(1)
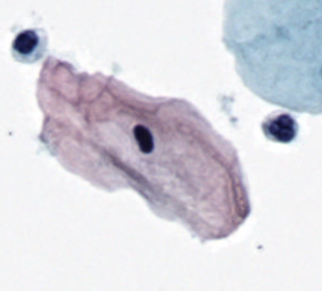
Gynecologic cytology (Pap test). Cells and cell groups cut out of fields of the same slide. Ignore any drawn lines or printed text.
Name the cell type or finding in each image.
Read as superficial squamous cell(s).
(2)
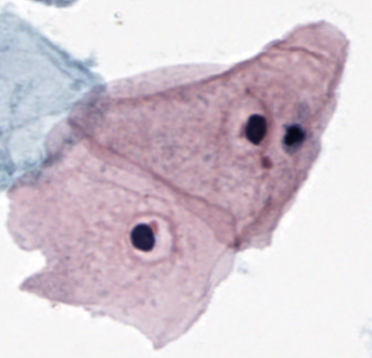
Interpretation: superficial squamous cell(s).
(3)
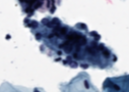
The finding here is endocervical glandular cell(s).
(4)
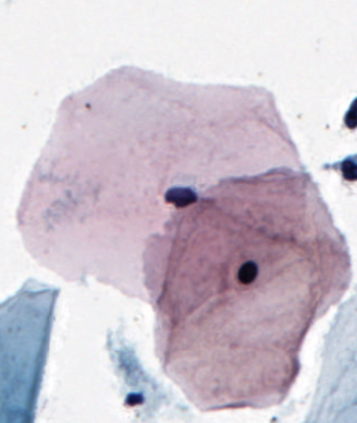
This shows superficial squamous cell(s).
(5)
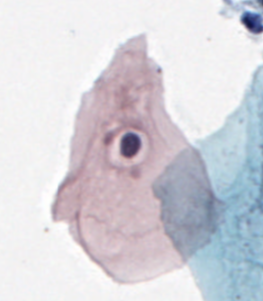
Superficial squamous cell(s).